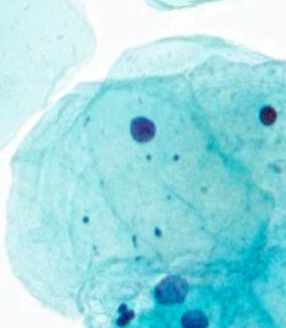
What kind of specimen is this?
Papanicolaou-stained cervical cytology.
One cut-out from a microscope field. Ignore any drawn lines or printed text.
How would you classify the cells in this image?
Interpretation: intermediate squamous cell(s).